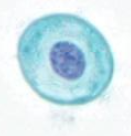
Gynecologic cytology (Pap test).
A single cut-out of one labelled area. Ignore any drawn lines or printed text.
Seen here: squamous metaplasia (category: non-neoplastic finding).